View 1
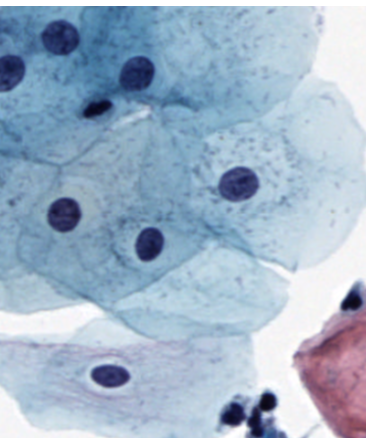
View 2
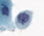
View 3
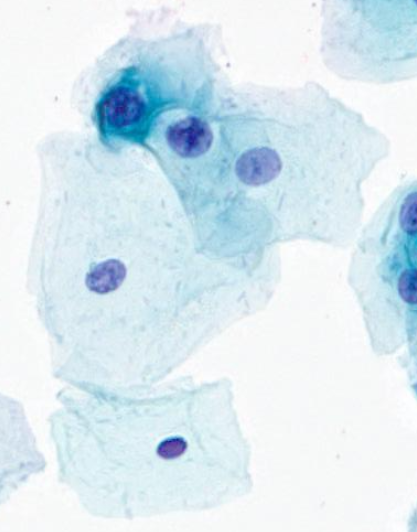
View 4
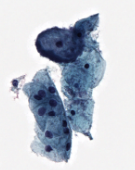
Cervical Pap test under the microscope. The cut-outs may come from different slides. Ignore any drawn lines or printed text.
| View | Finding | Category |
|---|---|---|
| 1 | intermediate squamous cell(s) | normal cellular component |
| 2 | HSIL | epithelial cell abnormality, squamous |
| 3 | intermediate squamous cell(s) | normal cellular component |
| 4 | Gardnerella vaginalis | organism |